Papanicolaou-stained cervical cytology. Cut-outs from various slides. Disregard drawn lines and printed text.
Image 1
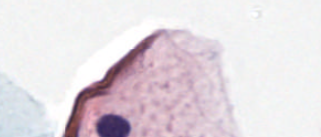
Superficial squamous cell(s). Category: normal cellular component.
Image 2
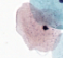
This shows superficial squamous cell(s).
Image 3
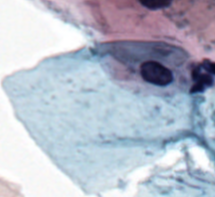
Intermediate squamous cell(s). Category: normal cellular component.
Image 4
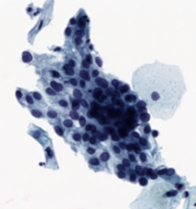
ASC-H.
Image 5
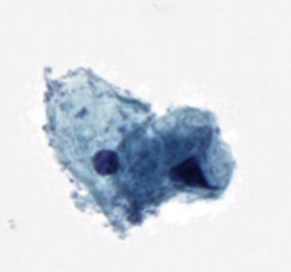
Intermediate squamous cell(s). Category: normal cellular component.